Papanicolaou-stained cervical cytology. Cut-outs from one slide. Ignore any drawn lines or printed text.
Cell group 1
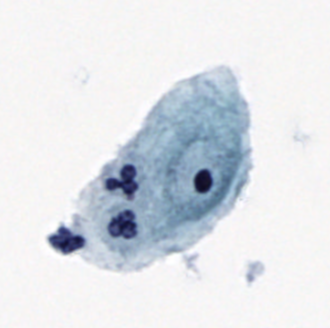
Superficial squamous cell(s). Category: normal cellular component.
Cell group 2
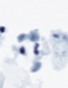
Trichomonas vaginalis.
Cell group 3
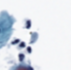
Seen here: Trichomonas vaginalis (category: organism).
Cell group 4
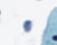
Trichomonas vaginalis.
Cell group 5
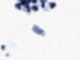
This shows Trichomonas vaginalis.